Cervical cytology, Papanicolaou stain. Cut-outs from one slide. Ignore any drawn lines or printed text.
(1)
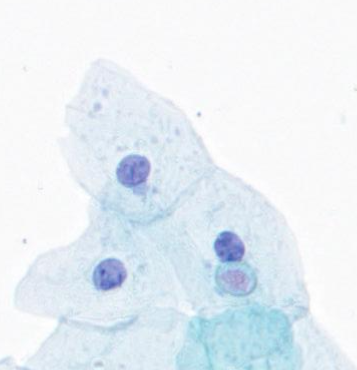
This shows intermediate squamous cell(s).
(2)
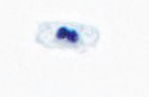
Interpretation: polymorphonuclear neutrophil(s).
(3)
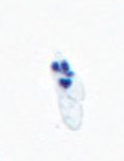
Read as polymorphonuclear neutrophil(s).
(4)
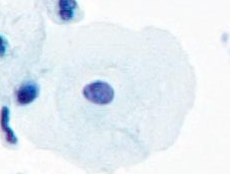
Intermediate squamous cell(s). Category: normal cellular component.